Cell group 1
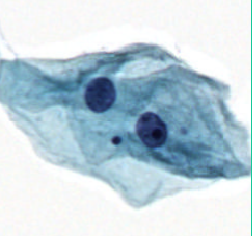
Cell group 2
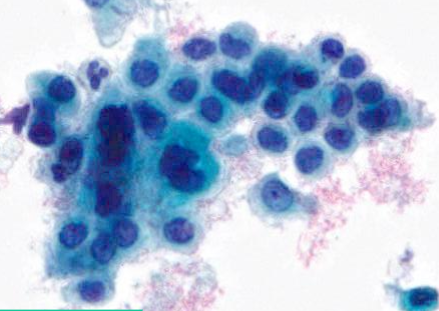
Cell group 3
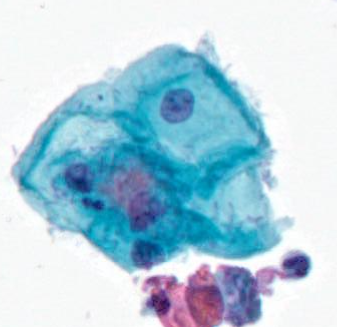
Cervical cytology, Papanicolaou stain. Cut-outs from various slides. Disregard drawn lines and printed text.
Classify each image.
Cell group 1: ASC-US
Cell group 2: high-grade squamous intraepithelial lesion (HSIL)
Cell group 3: intermediate squamous cell(s)